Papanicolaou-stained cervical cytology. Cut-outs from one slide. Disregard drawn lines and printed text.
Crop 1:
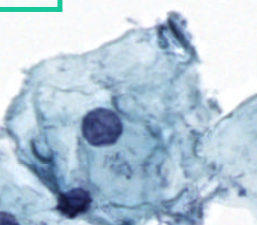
Intermediate squamous cell(s).
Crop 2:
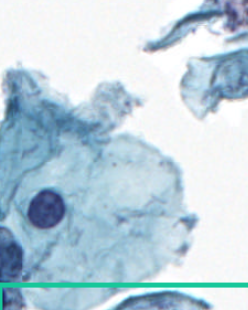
This shows intermediate squamous cell(s).
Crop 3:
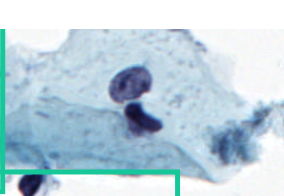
Read as intermediate squamous cell(s).
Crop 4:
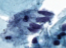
Read as endocervical glandular cell(s).
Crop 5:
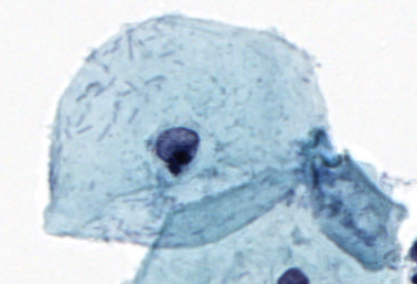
Read as intermediate squamous cell(s).